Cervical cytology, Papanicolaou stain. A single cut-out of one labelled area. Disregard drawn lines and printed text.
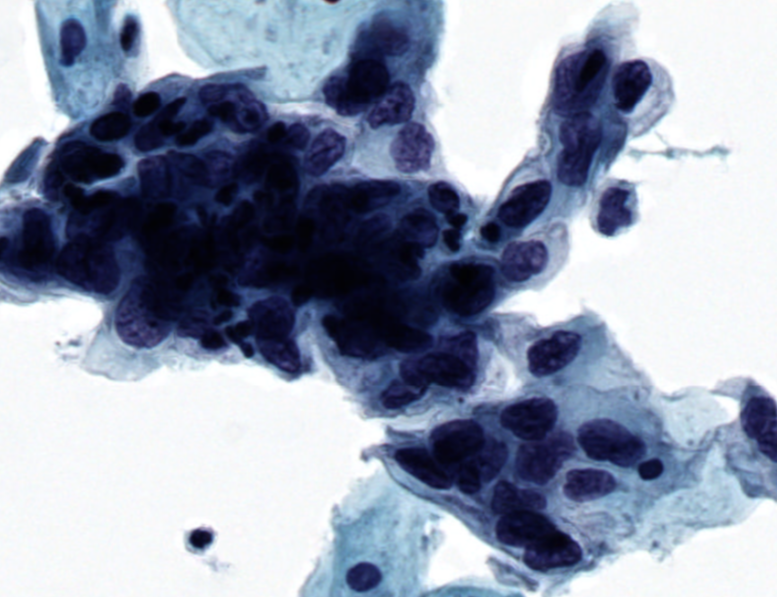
Finding: HSIL
Category: epithelial cell abnormality, squamous